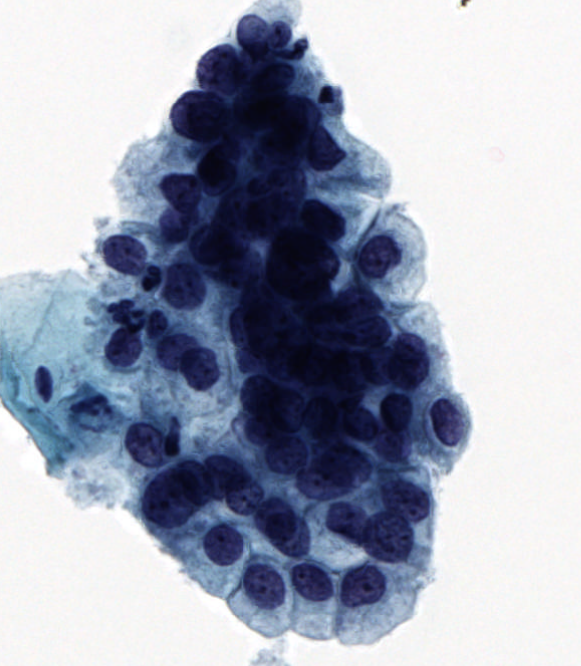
Pap test, light microscopy.
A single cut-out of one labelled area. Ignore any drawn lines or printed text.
Interpretation: HSIL.